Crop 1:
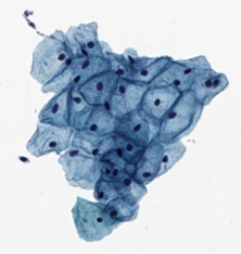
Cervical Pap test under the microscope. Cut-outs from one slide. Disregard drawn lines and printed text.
Pregnancy-associated change. Category: non-neoplastic finding.
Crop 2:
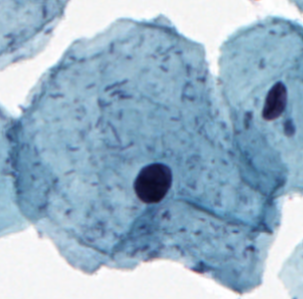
The finding here is intermediate squamous cell(s).
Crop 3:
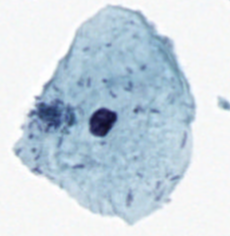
The finding here is intermediate squamous cell(s).
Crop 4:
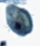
The finding here is pregnancy-associated change.
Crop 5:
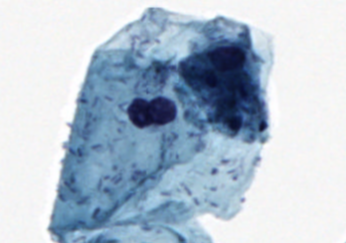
Intermediate squamous cell(s).